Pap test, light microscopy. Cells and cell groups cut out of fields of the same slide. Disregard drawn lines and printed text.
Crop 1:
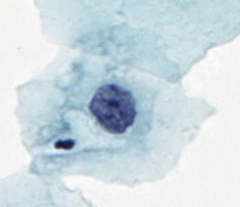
{"finding": "intermediate squamous cell(s)", "category": "normal cellular component"}
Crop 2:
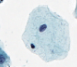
{"finding": "intermediate squamous cell(s)", "category": "normal cellular component"}